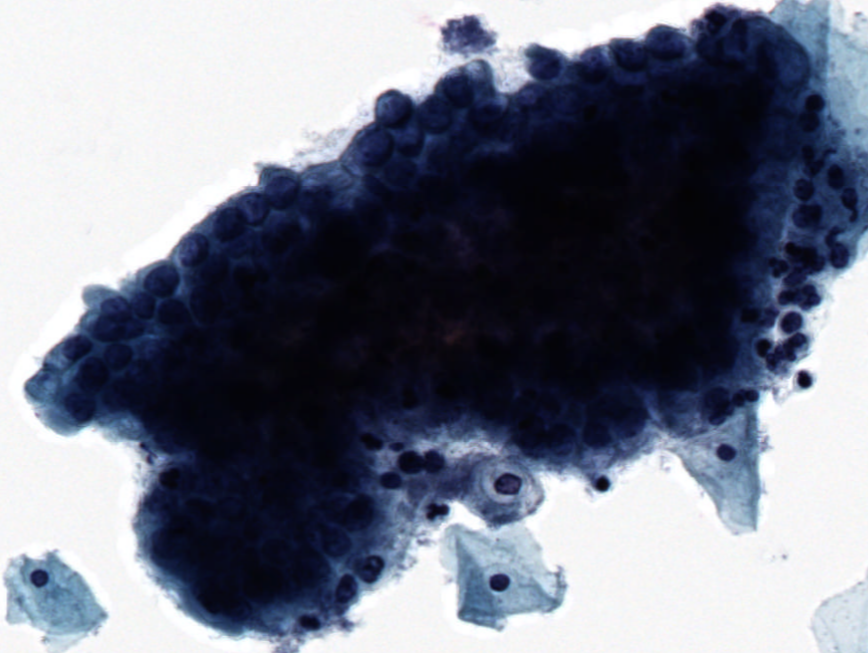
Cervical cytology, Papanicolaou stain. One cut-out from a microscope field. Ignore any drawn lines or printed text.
Seen here: endocervical cell(s) (category: normal cellular component).